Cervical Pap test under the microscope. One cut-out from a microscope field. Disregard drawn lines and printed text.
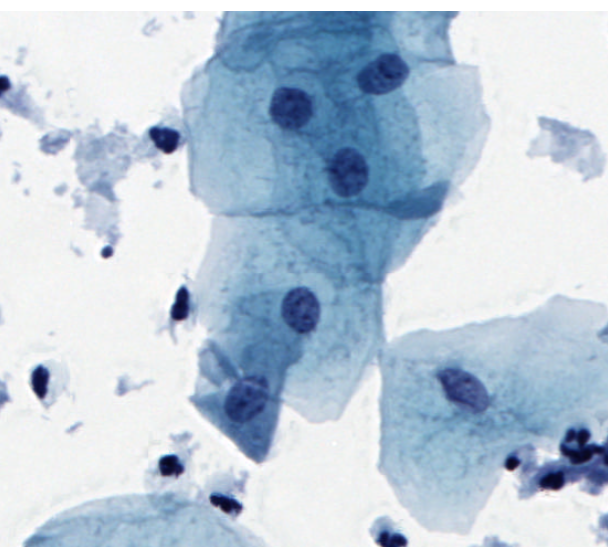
Seen here: intermediate squamous cell(s) (category: normal cellular component).